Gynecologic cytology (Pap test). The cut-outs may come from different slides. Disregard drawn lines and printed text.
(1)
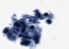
Read as polymorphonuclear neutrophil(s).
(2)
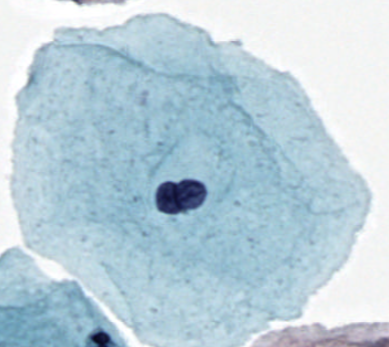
Interpretation: intermediate squamous cell(s).
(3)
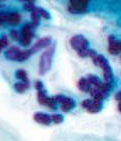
This shows polymorphonuclear neutrophil(s).
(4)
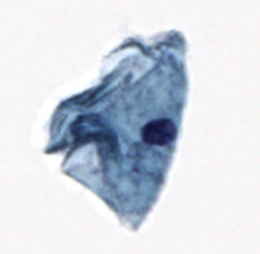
The finding here is intermediate squamous cell(s).